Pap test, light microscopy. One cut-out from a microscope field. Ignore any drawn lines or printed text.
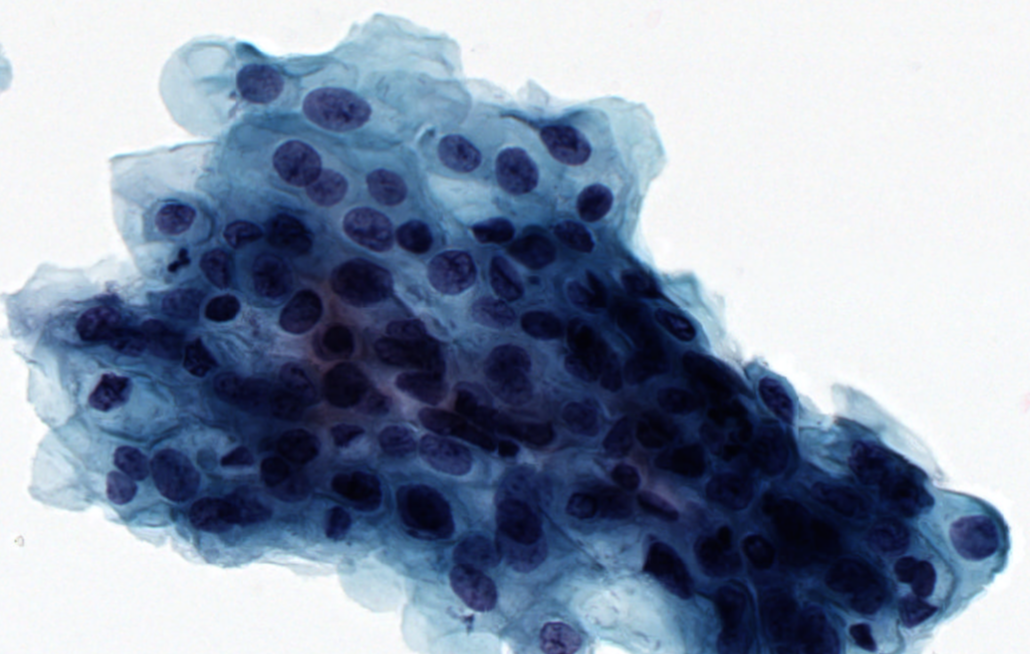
{"finding": "ASC-US", "category": "epithelial cell abnormality, squamous"}